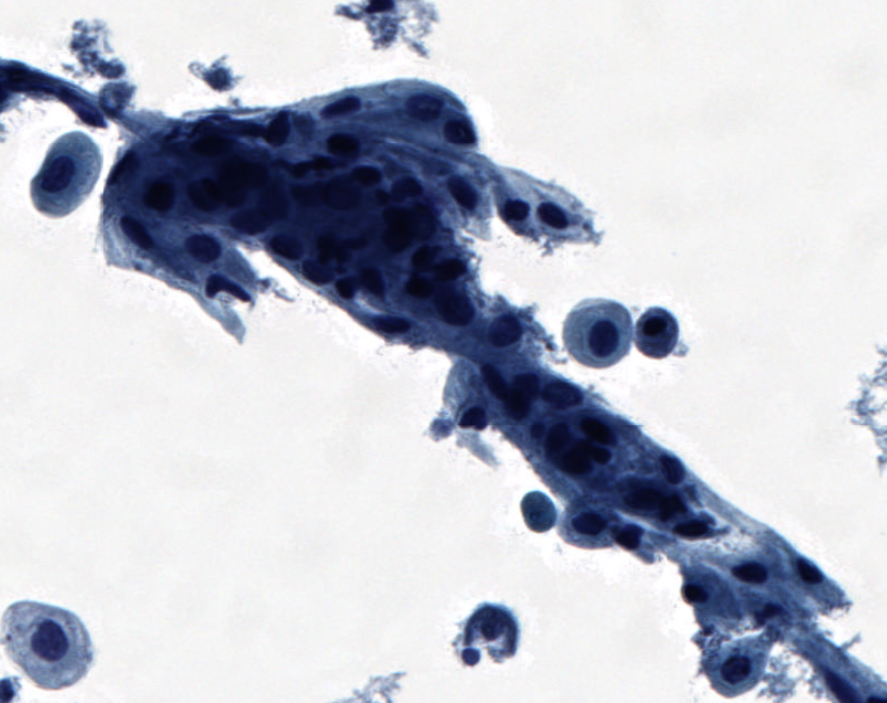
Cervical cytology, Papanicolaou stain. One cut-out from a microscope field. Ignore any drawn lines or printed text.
The finding here is parabasal cell(s).